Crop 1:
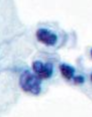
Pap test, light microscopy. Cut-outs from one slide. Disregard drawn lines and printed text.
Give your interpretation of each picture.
Neutrophil(s).
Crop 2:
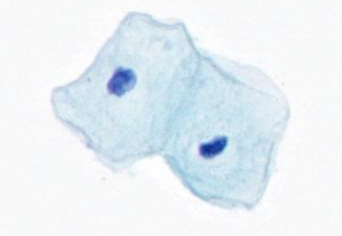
The finding here is superficial squamous cell(s).
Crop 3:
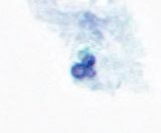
Neutrophil(s).
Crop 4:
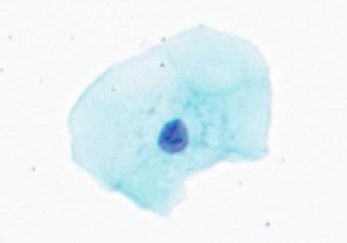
The finding here is intermediate squamous cell(s).